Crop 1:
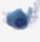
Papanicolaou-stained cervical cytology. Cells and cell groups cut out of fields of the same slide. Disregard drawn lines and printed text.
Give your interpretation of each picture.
The finding here is parabasal cell(s).
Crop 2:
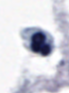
The finding here is neutrophil(s).